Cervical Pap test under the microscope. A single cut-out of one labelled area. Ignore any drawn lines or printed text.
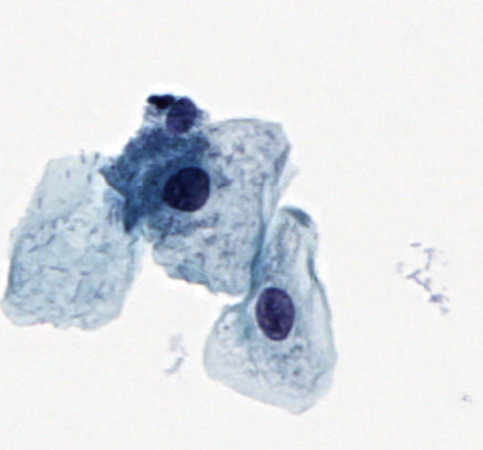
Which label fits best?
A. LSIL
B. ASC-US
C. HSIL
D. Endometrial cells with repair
B. ASC-US